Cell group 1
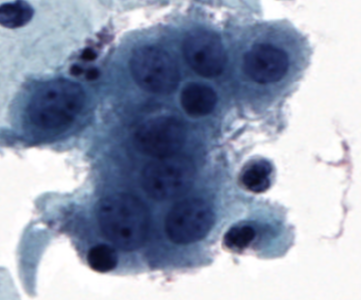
Papanicolaou-stained cervical cytology.
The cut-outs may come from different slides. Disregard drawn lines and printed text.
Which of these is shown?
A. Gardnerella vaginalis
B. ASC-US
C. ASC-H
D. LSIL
C. ASC-H
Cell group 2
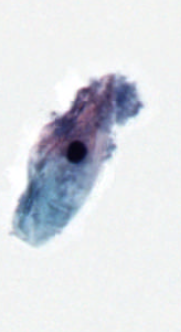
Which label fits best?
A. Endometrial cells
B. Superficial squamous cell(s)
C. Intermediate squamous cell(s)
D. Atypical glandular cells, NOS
B. Superficial squamous cell(s)
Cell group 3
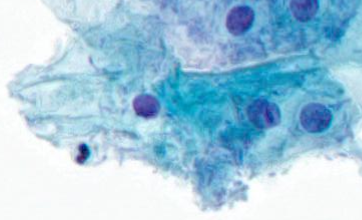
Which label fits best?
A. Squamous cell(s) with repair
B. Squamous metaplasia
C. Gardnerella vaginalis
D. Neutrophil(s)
C. Gardnerella vaginalis